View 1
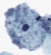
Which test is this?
Cervical Pap test under the microscope.
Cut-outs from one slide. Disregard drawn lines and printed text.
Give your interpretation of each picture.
Shift in flora suggestive of bacterial vaginosis. Category: organism.
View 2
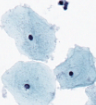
Superficial squamous cell(s).
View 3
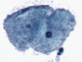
Shift in flora suggestive of bacterial vaginosis.
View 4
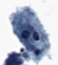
This shows shift in flora suggestive of bacterial vaginosis.